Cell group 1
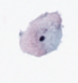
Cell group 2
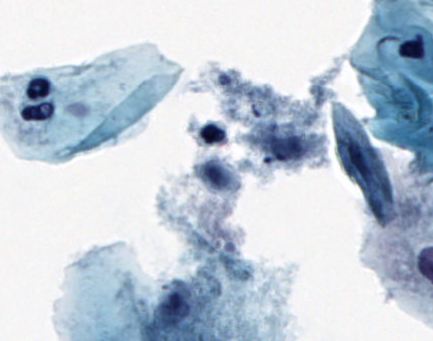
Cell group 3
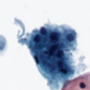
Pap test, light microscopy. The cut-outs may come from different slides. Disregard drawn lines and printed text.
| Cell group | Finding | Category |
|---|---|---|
| 1 | superficial squamous cell(s) | normal cellular component |
| 2 | Trichomonas vaginalis | organism |
| 3 | squamous metaplasia | non-neoplastic finding |